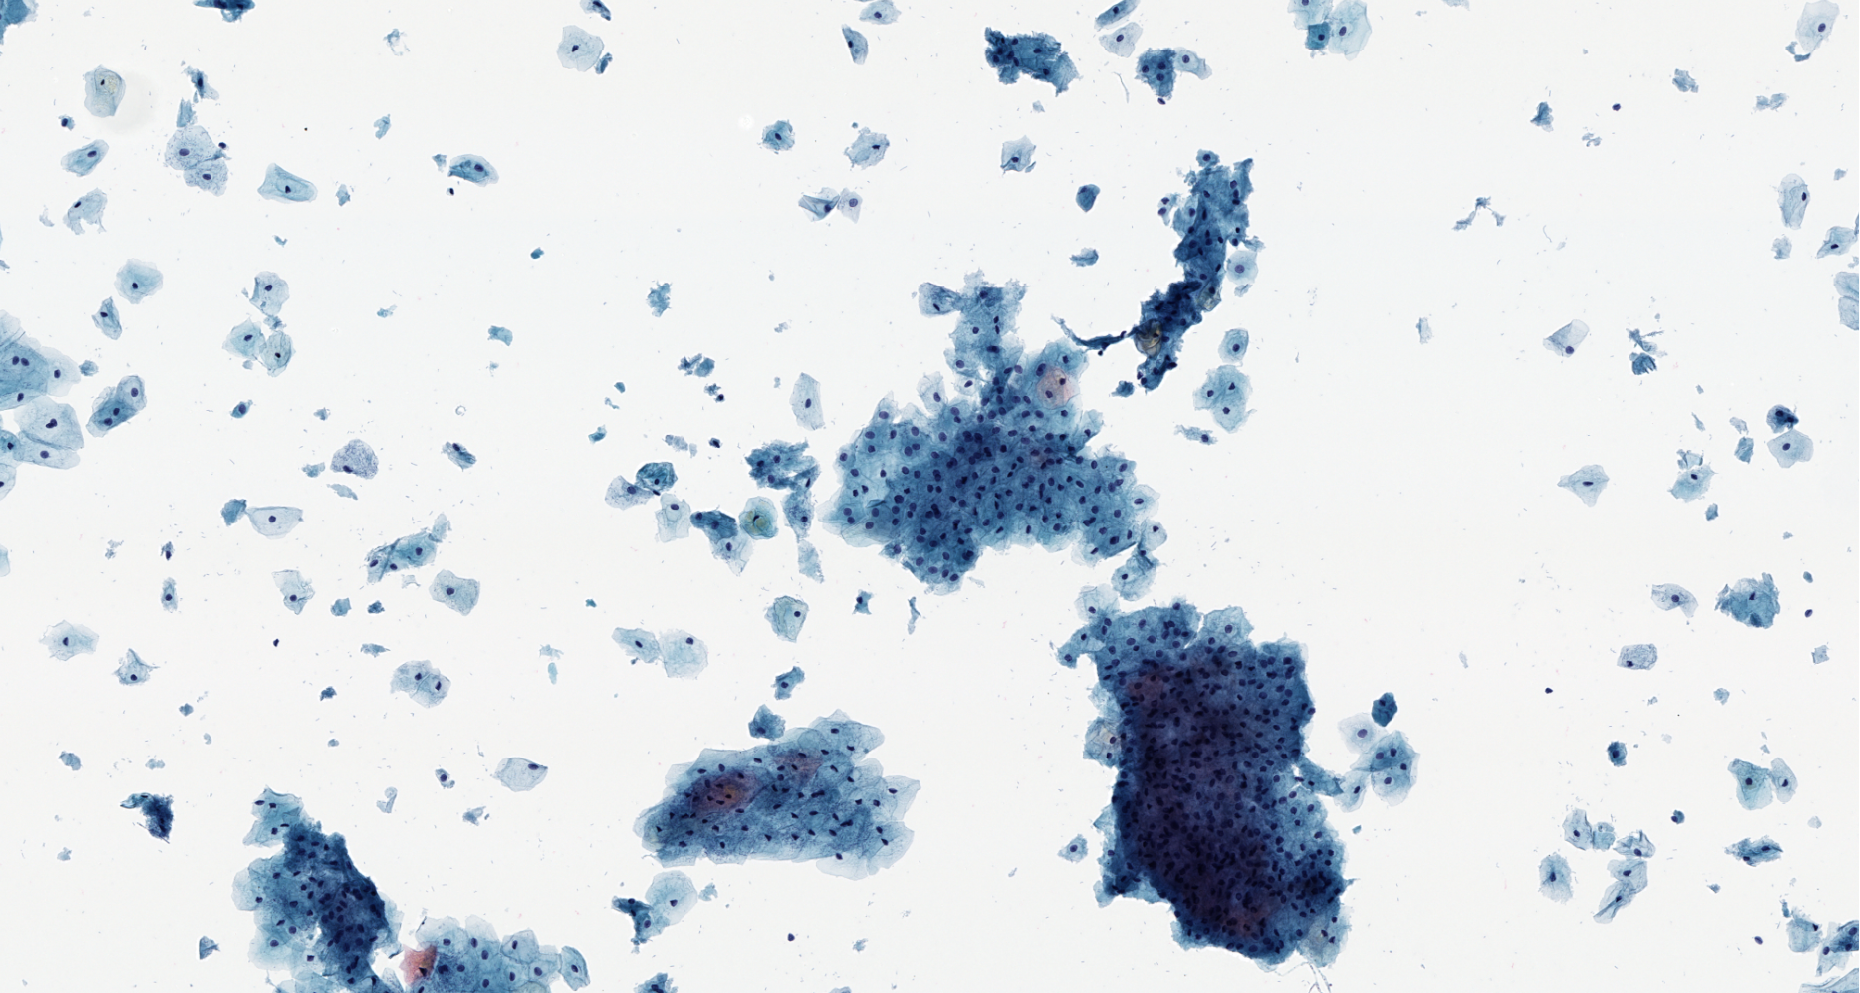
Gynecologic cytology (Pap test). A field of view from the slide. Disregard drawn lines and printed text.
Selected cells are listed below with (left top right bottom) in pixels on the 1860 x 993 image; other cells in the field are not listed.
Superficial squamous cell(s) at (208 264 318 387)
Superficial squamous cell(s) at (1179 315 1266 438)
Fungal organisms morphologically consistent with Candida spp. at (1260 946 1338 987)